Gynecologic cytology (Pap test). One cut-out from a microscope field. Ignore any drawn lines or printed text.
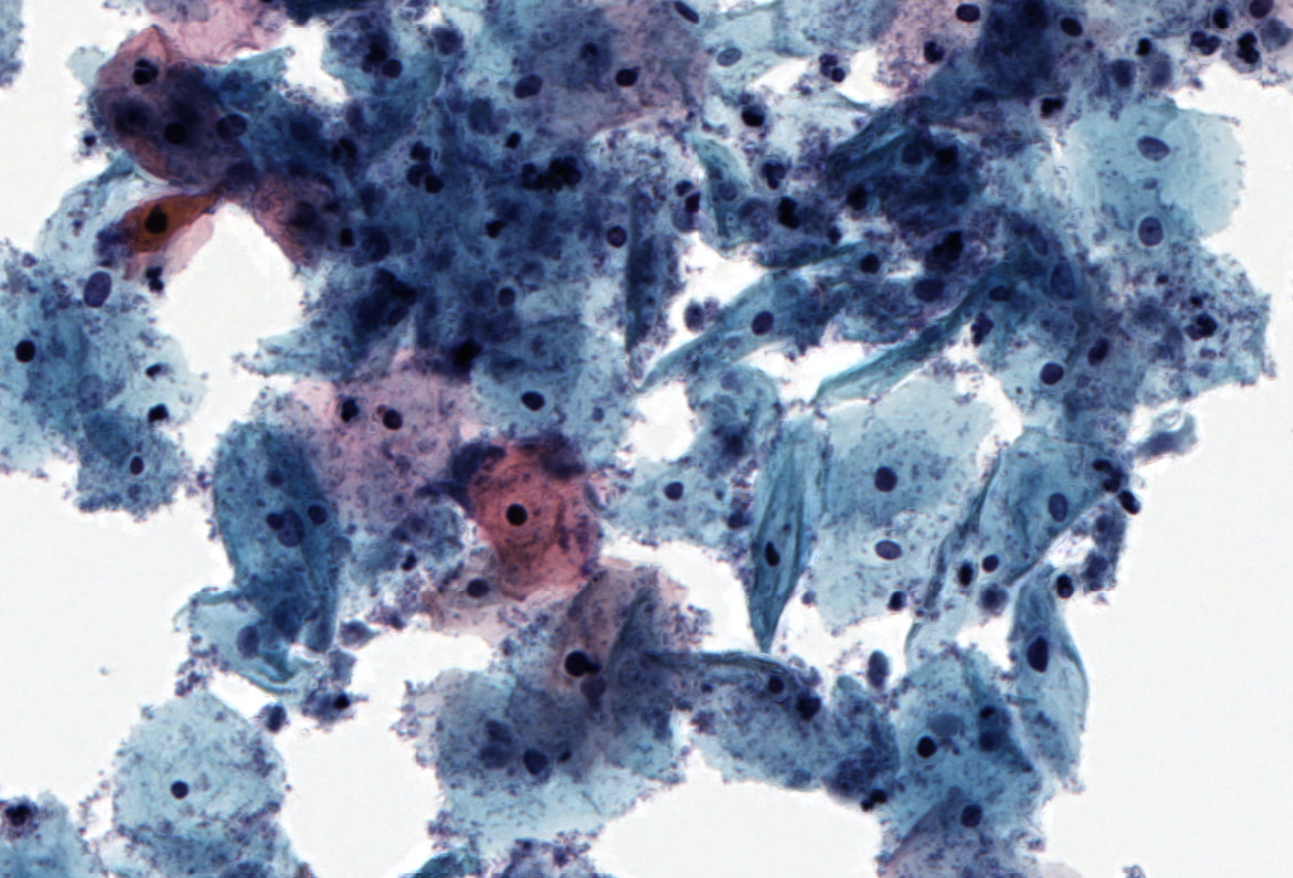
Read as shift in flora suggestive of bacterial vaginosis.